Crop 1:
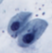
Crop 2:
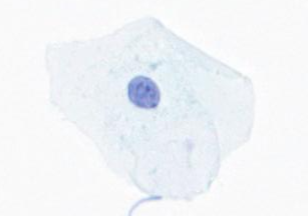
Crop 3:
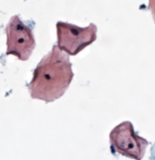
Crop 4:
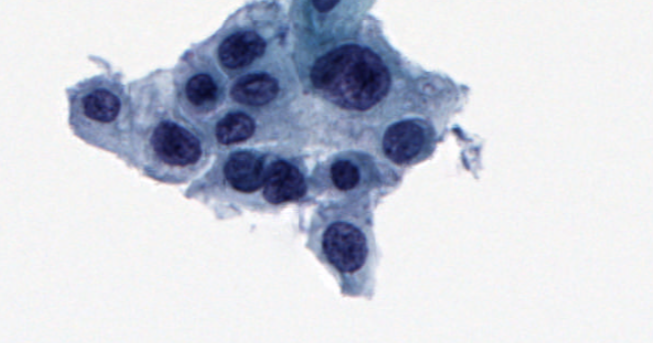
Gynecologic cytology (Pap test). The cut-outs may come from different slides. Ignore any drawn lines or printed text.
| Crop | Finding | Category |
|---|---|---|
| 1 | atypical squamous cells of undetermined significance (ASC-US) | epithelial cell abnormality, squamous |
| 2 | intermediate squamous cell(s) | normal cellular component |
| 3 | superficial squamous cell(s) | normal cellular component |
| 4 | HSIL | epithelial cell abnormality, squamous |